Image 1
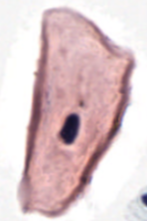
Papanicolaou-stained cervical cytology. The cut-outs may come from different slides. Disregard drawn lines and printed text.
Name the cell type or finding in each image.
Interpretation: superficial squamous cell(s).
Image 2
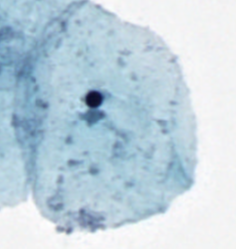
Read as superficial squamous cell(s).
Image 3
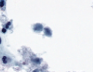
Read as Trichomonas vaginalis.
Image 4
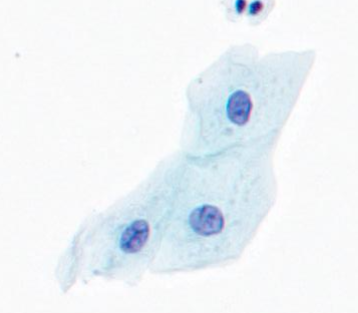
This shows intermediate squamous cell(s).
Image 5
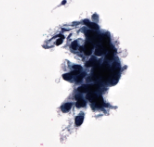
The finding here is squamous cell carcinoma.
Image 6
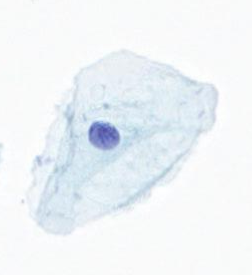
Seen here: intermediate squamous cell(s) (category: normal cellular component).
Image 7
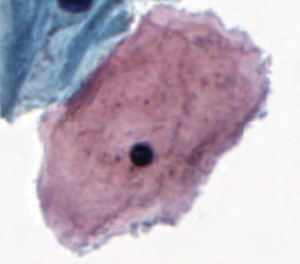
This shows superficial squamous cell(s).
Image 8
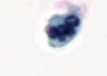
This shows neutrophil(s).